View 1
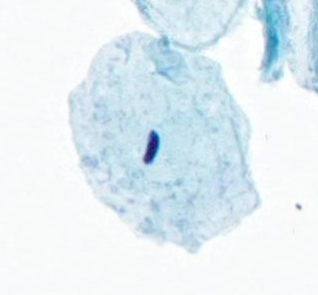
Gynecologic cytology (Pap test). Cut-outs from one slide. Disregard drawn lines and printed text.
Superficial squamous cell(s).
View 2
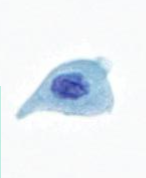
Seen here: atypical squamous cells of undetermined significance (ASC-US) (category: epithelial cell abnormality, squamous).